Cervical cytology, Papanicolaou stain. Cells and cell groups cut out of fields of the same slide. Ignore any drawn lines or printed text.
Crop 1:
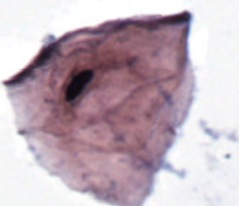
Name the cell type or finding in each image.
The finding here is superficial squamous cell(s).
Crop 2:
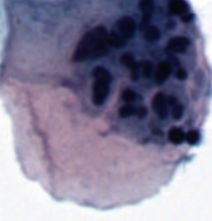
Seen here: superficial squamous cell(s) (category: normal cellular component).
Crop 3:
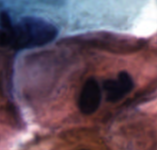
This shows superficial squamous cell(s).
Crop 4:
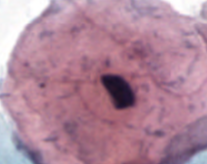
Superficial squamous cell(s). Category: normal cellular component.
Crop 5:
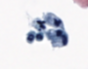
This shows polymorphonuclear neutrophil(s).
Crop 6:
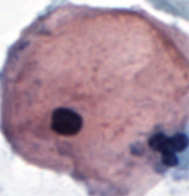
Seen here: superficial squamous cell(s) (category: normal cellular component).
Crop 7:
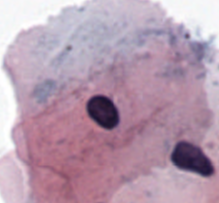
Superficial squamous cell(s).
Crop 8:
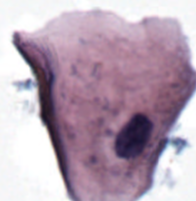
Superficial squamous cell(s). Category: normal cellular component.